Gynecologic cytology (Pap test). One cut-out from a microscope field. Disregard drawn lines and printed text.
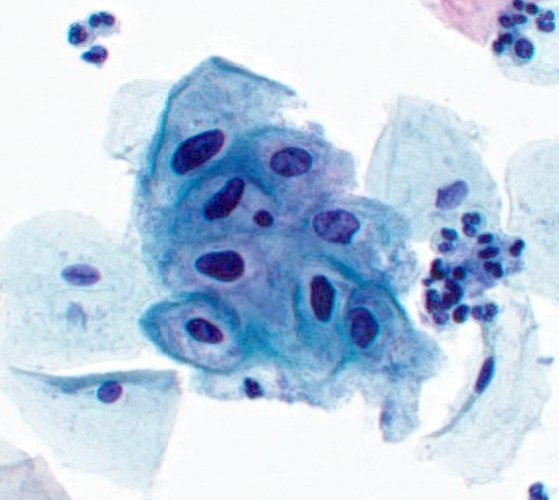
{"finding": "LSIL", "category": "epithelial cell abnormality, squamous"}